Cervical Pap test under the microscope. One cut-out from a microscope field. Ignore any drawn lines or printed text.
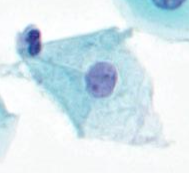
{"finding": "intermediate squamous cell(s)", "category": "normal cellular component"}